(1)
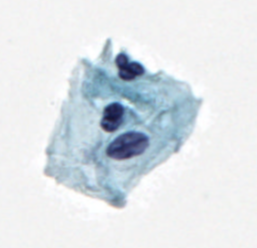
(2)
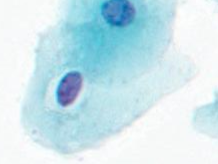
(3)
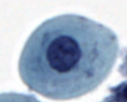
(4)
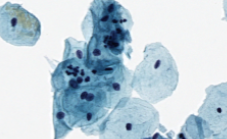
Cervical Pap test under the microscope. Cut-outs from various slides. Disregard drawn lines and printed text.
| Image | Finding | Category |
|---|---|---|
| 1 | intermediate squamous cell(s) | normal cellular component |
| 2 | squamous cell(s) with a perinuclear halo | - |
| 3 | parabasal cell(s) | normal cellular component |
| 4 | intermediate squamous cell(s) | normal cellular component |